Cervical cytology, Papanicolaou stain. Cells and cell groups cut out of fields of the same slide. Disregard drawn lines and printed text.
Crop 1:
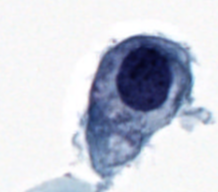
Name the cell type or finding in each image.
HSIL.
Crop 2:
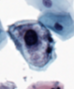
Low-grade squamous intraepithelial lesion (LSIL).
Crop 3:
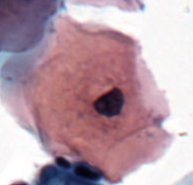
Interpretation: superficial squamous cell(s).
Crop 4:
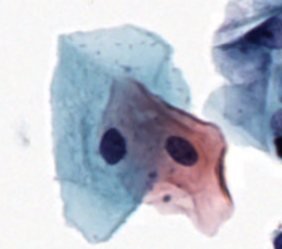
This shows low-grade squamous intraepithelial lesion (LSIL).
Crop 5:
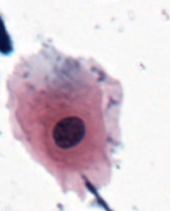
Interpretation: atypical squamous cells of undetermined significance (ASC-US).